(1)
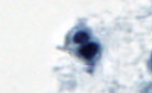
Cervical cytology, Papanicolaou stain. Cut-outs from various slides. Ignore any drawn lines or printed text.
Interpretation: neutrophil(s).
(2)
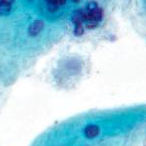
Trichomonas vaginalis.
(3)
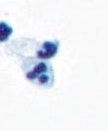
Interpretation: neutrophil(s).